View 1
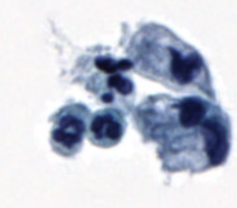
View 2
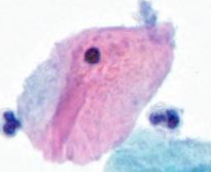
Gynecologic cytology (Pap test).
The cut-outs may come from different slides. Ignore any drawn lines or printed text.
View 1: endocervical cell(s)
View 2: superficial squamous cell(s)